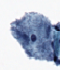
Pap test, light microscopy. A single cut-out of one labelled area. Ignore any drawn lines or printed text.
Gardnerella vaginalis (shift in flora suggestive of bacterial vaginosis).